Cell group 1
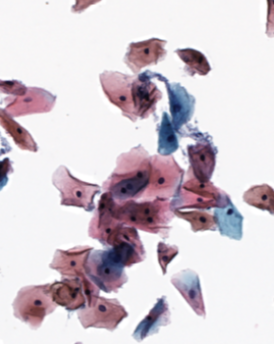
Pap test, light microscopy.
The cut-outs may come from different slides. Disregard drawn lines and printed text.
This shows superficial squamous cell(s).
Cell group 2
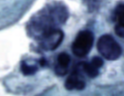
Interpretation: atypical squamous cells, cannot exclude HSIL (ASC-H).
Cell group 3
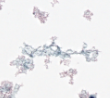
The finding here is fungal organisms morphologically consistent with Candida spp.
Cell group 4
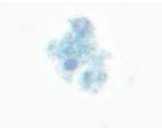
Seen here: Trichomonas vaginalis (category: organism).
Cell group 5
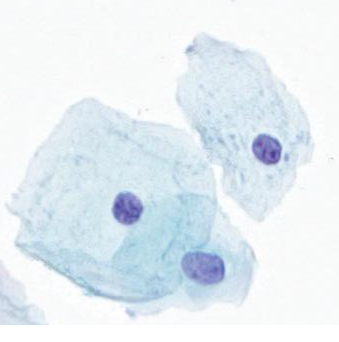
The finding here is intermediate squamous cell(s).
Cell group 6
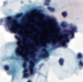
Read as endocervical cell(s).
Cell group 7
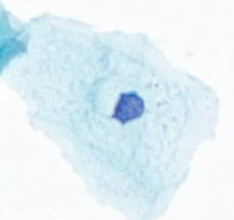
Interpretation: intermediate squamous cell(s).
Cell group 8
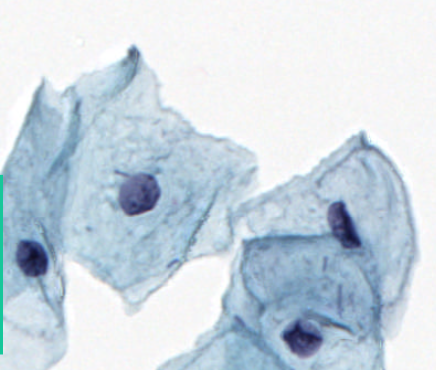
Read as intermediate squamous cell(s).